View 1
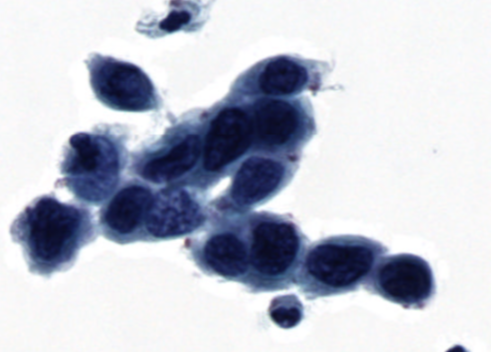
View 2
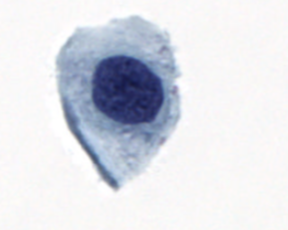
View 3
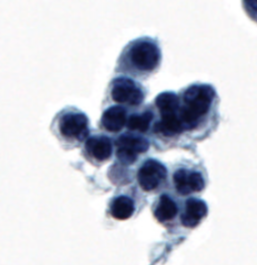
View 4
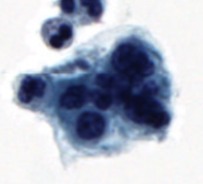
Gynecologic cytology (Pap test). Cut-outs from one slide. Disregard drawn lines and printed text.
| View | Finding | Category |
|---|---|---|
| 1 | HSIL | epithelial cell abnormality, squamous |
| 2 | ASC-H | epithelial cell abnormality, squamous |
| 3 | HSIL | epithelial cell abnormality, squamous |
| 4 | HSIL | epithelial cell abnormality, squamous |